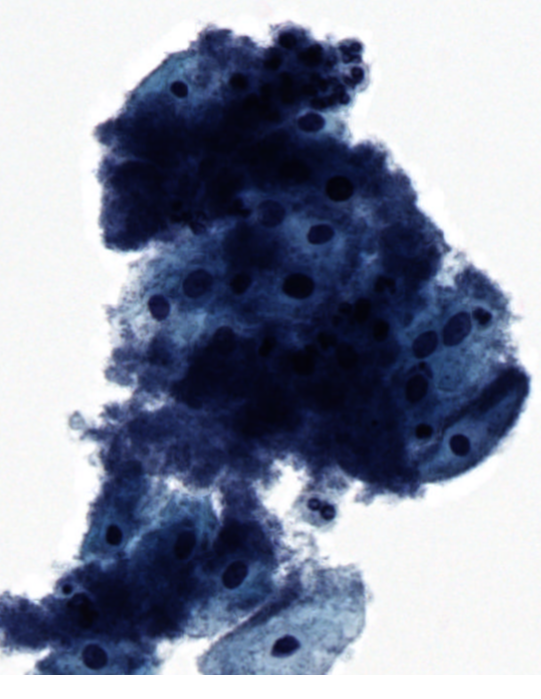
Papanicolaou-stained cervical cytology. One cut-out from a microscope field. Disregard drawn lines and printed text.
Finding: shift in flora suggestive of bacterial vaginosis
Category: organism